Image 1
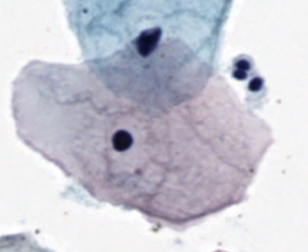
Pap test, light microscopy.
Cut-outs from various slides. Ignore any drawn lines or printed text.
The finding here is superficial squamous cell(s).
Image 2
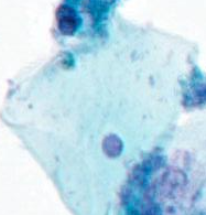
Seen here: superficial squamous cell(s) (category: normal cellular component).
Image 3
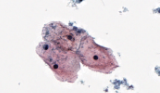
Seen here: superficial squamous cell(s) (category: normal cellular component).
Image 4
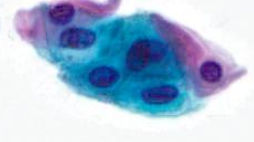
Read as squamous metaplasia.
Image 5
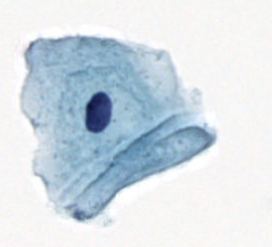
Read as intermediate squamous cell(s).
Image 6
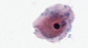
The finding here is shift in flora suggestive of bacterial vaginosis.
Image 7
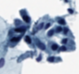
The finding here is endocervical glandular cell(s).
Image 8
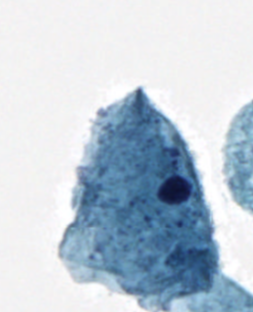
This shows intermediate squamous cell(s).